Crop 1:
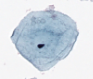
Gynecologic cytology (Pap test).
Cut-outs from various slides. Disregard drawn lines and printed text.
Finding: intermediate squamous cell(s)
Category: normal cellular component
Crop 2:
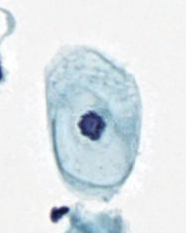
Finding: intermediate squamous cell(s)
Category: normal cellular component
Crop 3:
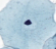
Finding: superficial squamous cell(s)
Category: normal cellular component
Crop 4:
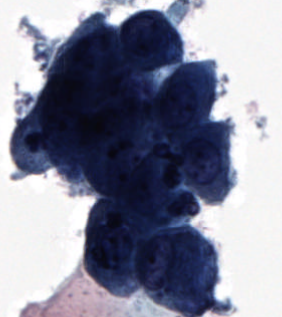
Finding: ASC-H
Category: epithelial cell abnormality, squamous
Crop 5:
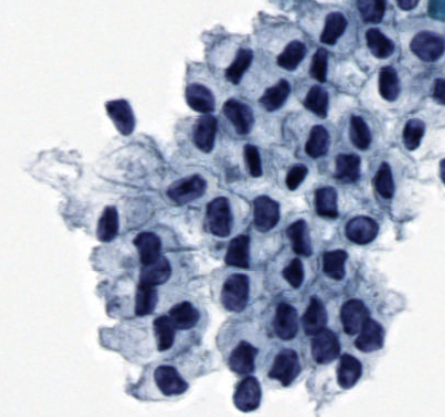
Finding: endocervical glandular cell(s)
Category: normal cellular component